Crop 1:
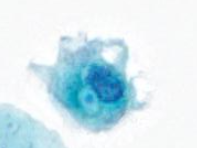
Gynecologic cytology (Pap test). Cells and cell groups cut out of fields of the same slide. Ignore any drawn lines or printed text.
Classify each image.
Squamous metaplasia. Category: non-neoplastic finding.
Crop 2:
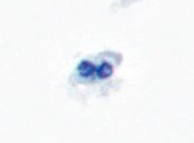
The finding here is polymorphonuclear neutrophil(s).
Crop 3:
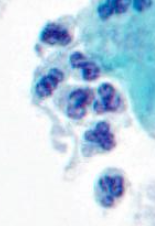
Read as polymorphonuclear neutrophil(s).
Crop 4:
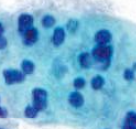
Read as polymorphonuclear neutrophil(s).
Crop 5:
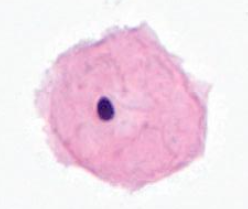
Read as superficial squamous cell(s).
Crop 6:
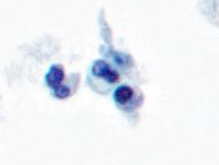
Read as polymorphonuclear neutrophil(s).
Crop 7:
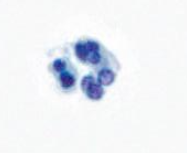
Interpretation: polymorphonuclear neutrophil(s).
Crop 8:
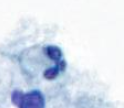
This shows polymorphonuclear neutrophil(s).